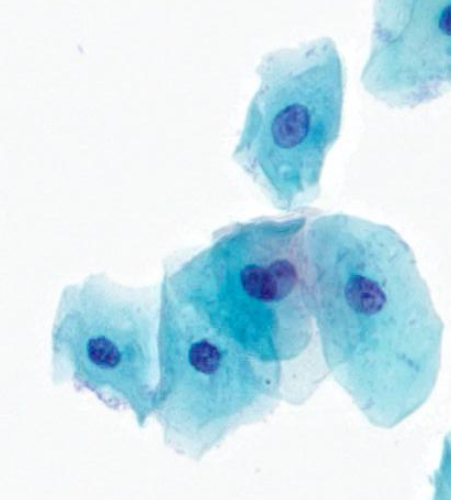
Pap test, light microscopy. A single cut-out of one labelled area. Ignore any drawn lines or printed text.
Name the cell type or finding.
The finding here is intermediate squamous cell(s).